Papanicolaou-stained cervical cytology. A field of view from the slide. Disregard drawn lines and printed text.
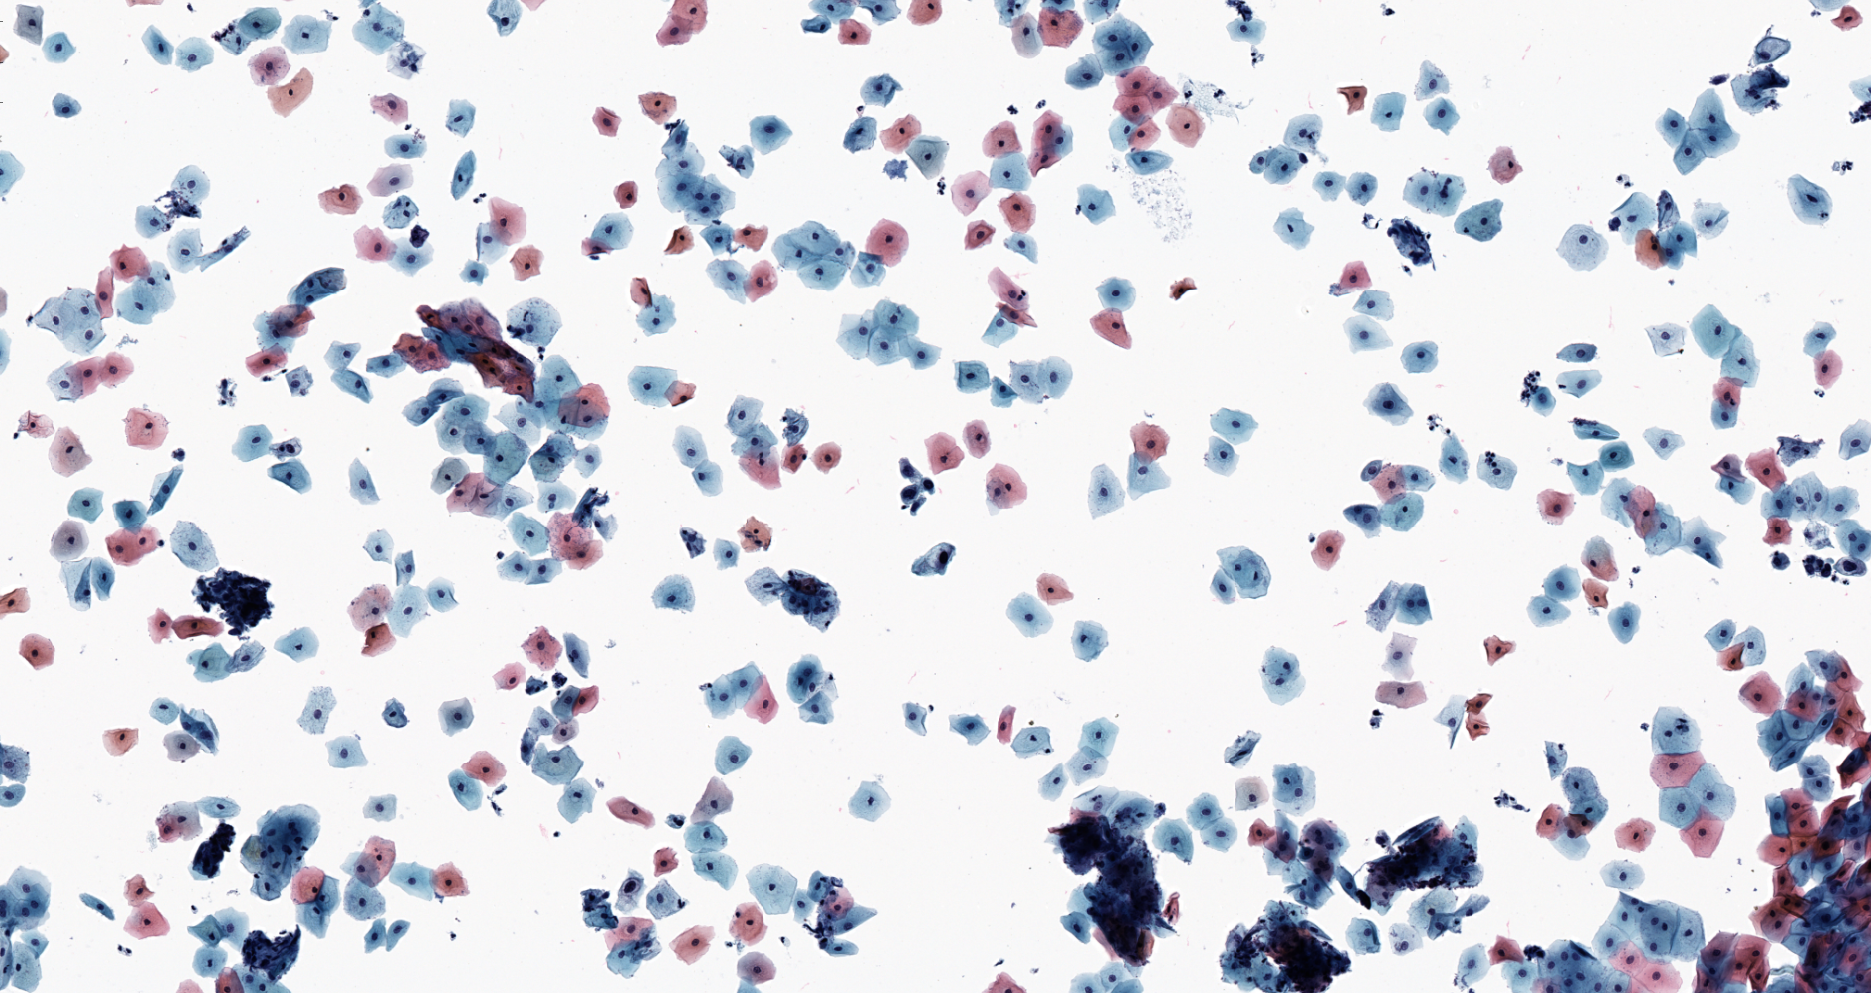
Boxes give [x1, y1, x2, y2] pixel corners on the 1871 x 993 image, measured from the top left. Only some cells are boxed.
Endocervical cell(s) at [180, 557, 290, 646]